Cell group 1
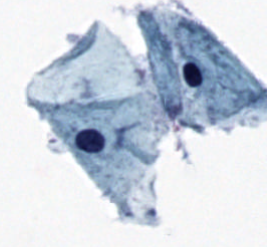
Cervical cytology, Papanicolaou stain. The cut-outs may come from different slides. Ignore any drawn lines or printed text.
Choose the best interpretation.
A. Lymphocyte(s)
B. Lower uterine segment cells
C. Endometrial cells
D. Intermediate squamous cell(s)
D. Intermediate squamous cell(s)
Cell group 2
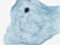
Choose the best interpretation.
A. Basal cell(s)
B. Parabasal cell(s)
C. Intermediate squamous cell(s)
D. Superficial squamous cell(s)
D. Superficial squamous cell(s)